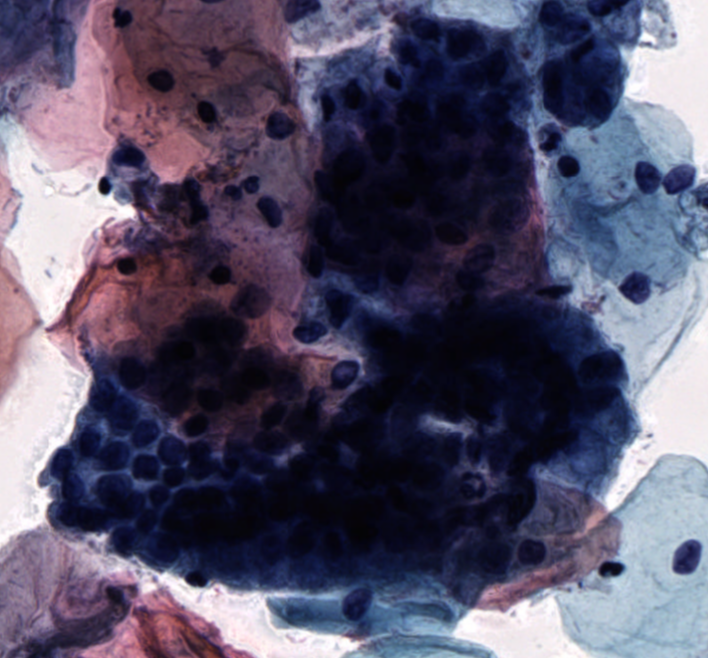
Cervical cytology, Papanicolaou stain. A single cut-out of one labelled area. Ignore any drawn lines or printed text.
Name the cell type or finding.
Endocervical glandular cell(s). Category: normal cellular component.